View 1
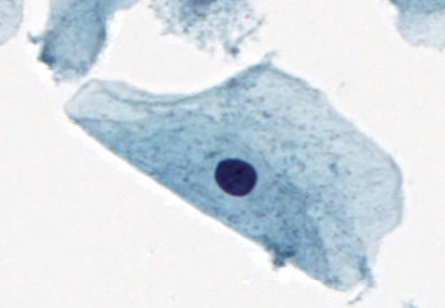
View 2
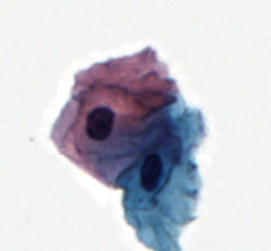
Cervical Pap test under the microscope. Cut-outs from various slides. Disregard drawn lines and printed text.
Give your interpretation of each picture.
View 1: intermediate squamous cell(s)
View 2: atypical squamous cells of undetermined significance (ASC-US)